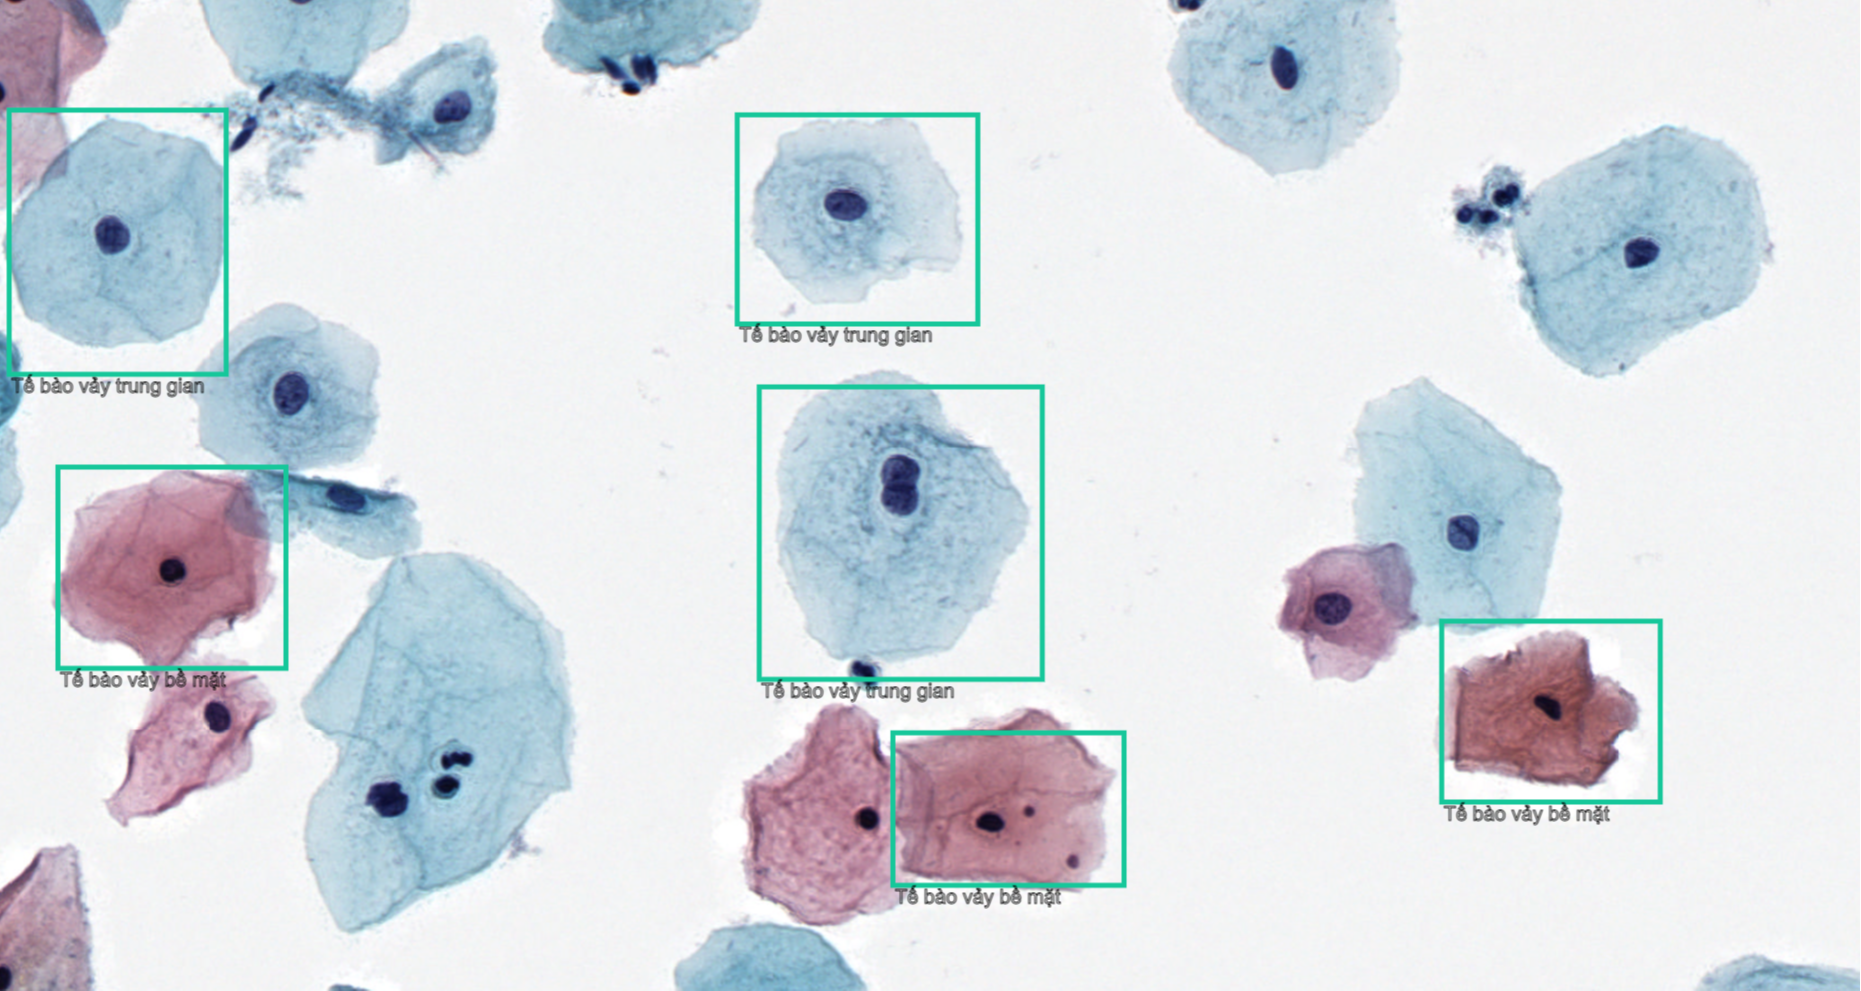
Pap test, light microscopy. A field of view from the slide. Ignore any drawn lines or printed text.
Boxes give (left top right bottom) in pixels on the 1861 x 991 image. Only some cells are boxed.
1. Intermediate squamous cell(s): (10 111 227 375)
2. Superficial squamous cell(s): (58 468 286 669)
3. Intermediate squamous cell(s): (738 115 978 324)
4. Intermediate squamous cell(s): (760 387 1043 680)
5. Superficial squamous cell(s): (893 733 1125 886)
6. Superficial squamous cell(s): (1442 622 1661 803)
7. Intermediate squamous cell(s): (1508 128 1794 383)